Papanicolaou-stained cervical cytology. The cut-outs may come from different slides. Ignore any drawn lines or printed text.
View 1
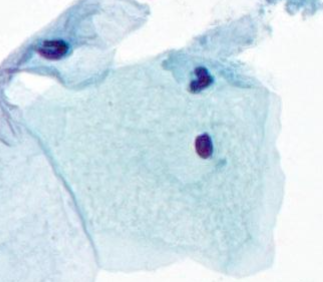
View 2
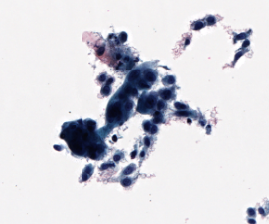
{"view_1": "superficial squamous cell(s)", "view_2": "squamous metaplasia"}